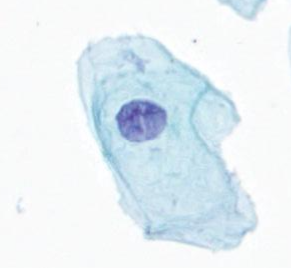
Papanicolaou-stained cervical cytology.
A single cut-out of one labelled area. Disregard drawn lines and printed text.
This shows intermediate squamous cell(s).